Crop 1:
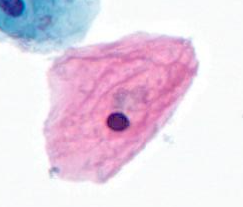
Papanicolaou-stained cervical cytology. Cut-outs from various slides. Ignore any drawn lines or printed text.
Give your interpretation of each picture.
Seen here: superficial squamous cell(s) (category: normal cellular component).
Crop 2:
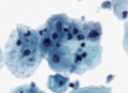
ASC-US. Category: epithelial cell abnormality, squamous.
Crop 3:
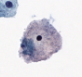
Read as Gardnerella vaginalis.
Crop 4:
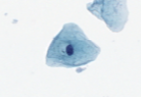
Read as intermediate squamous cell(s).